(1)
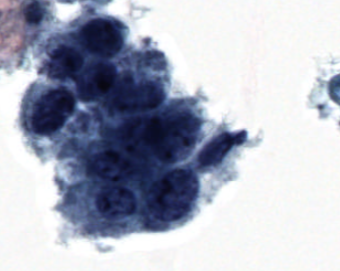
Pap test, light microscopy.
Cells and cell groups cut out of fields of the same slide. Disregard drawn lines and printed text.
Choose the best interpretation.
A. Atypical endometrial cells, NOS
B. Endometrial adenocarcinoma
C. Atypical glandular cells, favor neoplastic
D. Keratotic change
C. Atypical glandular cells, favor neoplastic
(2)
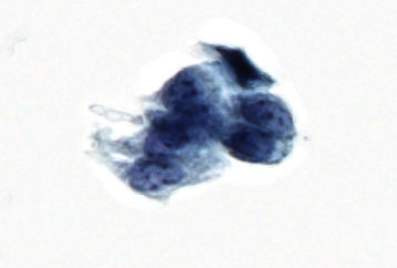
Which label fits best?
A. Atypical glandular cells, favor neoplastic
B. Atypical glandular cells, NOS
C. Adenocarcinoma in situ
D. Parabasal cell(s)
A. Atypical glandular cells, favor neoplastic
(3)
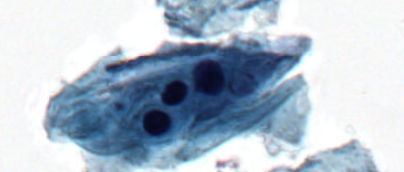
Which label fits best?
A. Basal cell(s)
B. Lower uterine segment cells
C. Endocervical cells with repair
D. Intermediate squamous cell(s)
D. Intermediate squamous cell(s)